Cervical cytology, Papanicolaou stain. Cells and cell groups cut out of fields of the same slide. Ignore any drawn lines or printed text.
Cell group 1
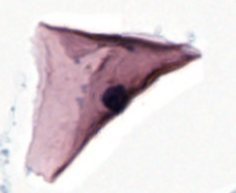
{"finding": "superficial squamous cell(s)", "category": "normal cellular component"}
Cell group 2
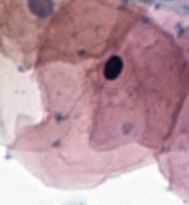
{"finding": "superficial squamous cell(s)", "category": "normal cellular component"}
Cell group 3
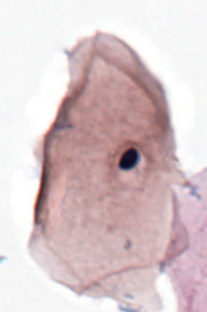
{"finding": "superficial squamous cell(s)", "category": "normal cellular component"}